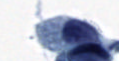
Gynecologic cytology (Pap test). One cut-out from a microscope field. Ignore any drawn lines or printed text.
Interpretation: endocervical cell(s).